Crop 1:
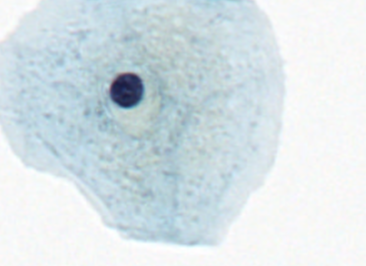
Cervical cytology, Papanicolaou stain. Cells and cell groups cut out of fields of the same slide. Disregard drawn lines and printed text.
Superficial squamous cell(s). Category: normal cellular component.
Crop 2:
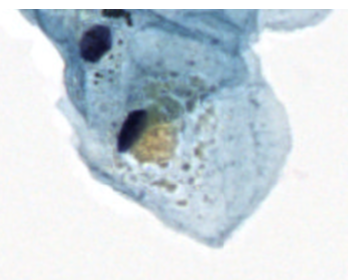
Seen here: superficial squamous cell(s) (category: normal cellular component).
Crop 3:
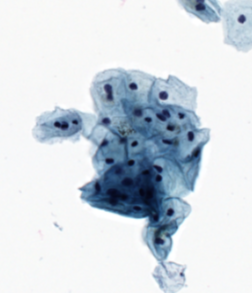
Intermediate squamous cell(s).
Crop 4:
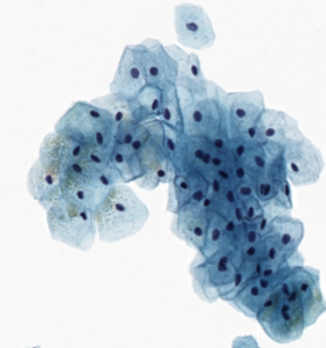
This shows intermediate squamous cell(s).
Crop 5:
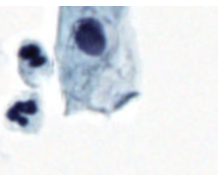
Interpretation: intermediate squamous cell(s).
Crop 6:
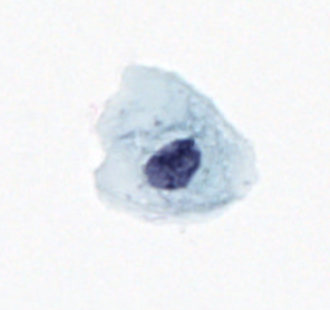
Read as intermediate squamous cell(s).